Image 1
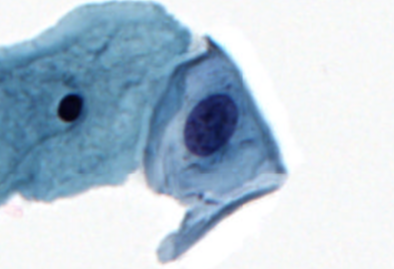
Cervical cytology, Papanicolaou stain.
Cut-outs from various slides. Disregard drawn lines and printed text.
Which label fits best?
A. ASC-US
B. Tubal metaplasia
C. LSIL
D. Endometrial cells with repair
A. ASC-US
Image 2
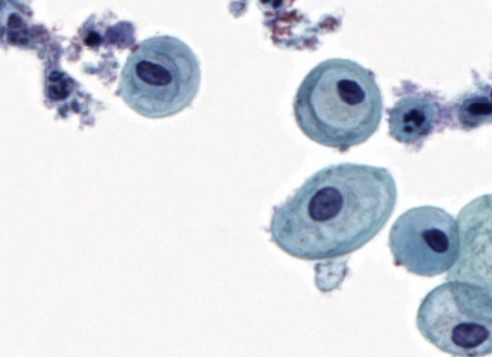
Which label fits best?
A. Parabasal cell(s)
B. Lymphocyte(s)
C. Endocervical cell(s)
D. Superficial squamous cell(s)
A. Parabasal cell(s)
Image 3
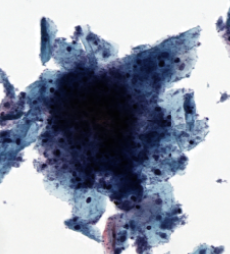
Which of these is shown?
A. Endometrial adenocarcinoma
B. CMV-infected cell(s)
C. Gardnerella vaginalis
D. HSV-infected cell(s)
C. Gardnerella vaginalis